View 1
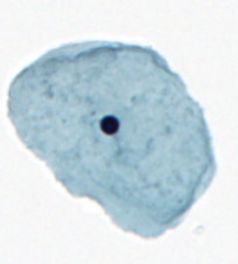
Pap test, light microscopy.
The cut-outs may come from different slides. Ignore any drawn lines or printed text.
Read as superficial squamous cell(s).
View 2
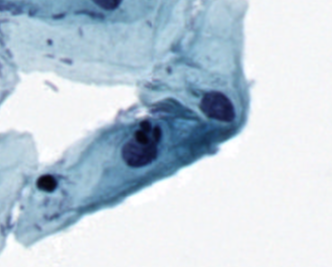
Intermediate squamous cell(s). Category: normal cellular component.
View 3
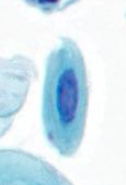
Read as squamous metaplasia.